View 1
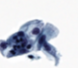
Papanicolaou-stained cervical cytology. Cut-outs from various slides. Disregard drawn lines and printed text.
Read as ASC-US.
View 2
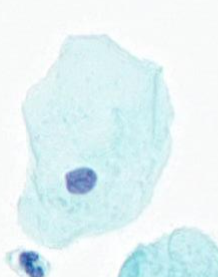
The finding here is intermediate squamous cell(s).
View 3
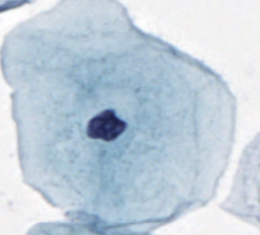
This shows intermediate squamous cell(s).
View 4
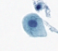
Read as parabasal cell(s).
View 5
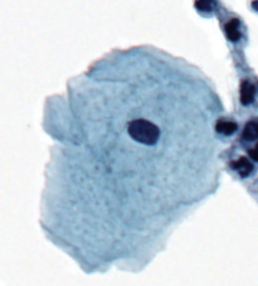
Intermediate squamous cell(s).
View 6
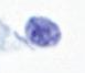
Interpretation: lymphocyte(s).
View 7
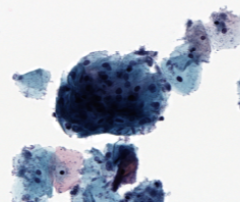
The finding here is Gardnerella vaginalis (shift in flora suggestive of bacterial vaginosis).
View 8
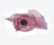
ASC-US. Category: epithelial cell abnormality, squamous.